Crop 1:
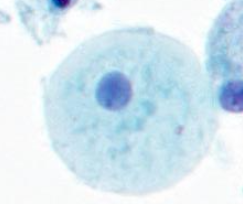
Cervical Pap test under the microscope.
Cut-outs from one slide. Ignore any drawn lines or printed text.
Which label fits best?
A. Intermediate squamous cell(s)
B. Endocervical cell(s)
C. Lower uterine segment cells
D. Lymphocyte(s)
A. Intermediate squamous cell(s)
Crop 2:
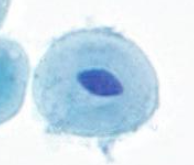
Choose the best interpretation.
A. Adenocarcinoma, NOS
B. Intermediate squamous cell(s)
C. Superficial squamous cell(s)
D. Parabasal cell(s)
D. Parabasal cell(s)